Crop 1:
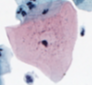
Cervical cytology, Papanicolaou stain.
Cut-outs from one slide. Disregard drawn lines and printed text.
Read as superficial squamous cell(s).
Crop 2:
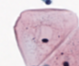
Superficial squamous cell(s).
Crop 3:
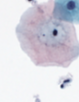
Interpretation: superficial squamous cell(s).
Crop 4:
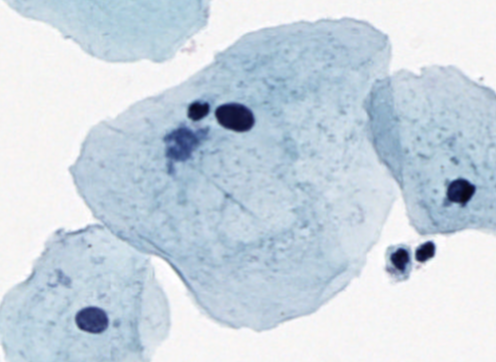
Read as superficial squamous cell(s).
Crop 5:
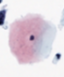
This shows superficial squamous cell(s).